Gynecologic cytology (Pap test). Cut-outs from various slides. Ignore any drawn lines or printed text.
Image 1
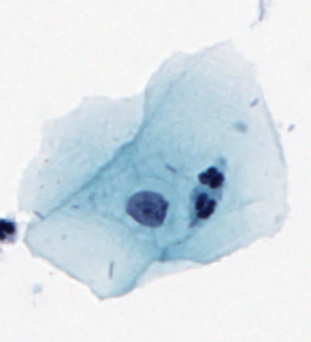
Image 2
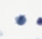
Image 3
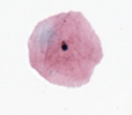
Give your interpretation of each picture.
Image 1: intermediate squamous cell(s)
Image 2: Trichomonas vaginalis
Image 3: superficial squamous cell(s)